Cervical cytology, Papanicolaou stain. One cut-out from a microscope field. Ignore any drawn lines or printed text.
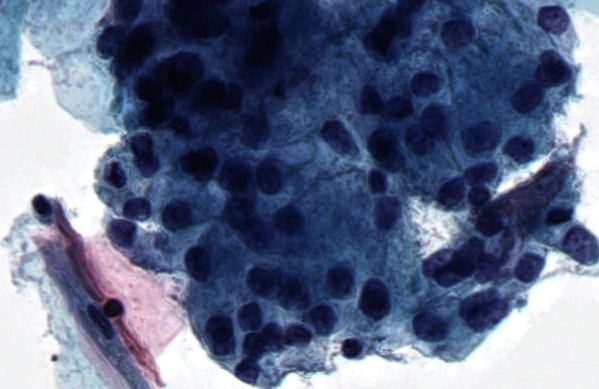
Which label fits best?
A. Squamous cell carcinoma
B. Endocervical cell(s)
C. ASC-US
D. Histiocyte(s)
B. Endocervical cell(s)